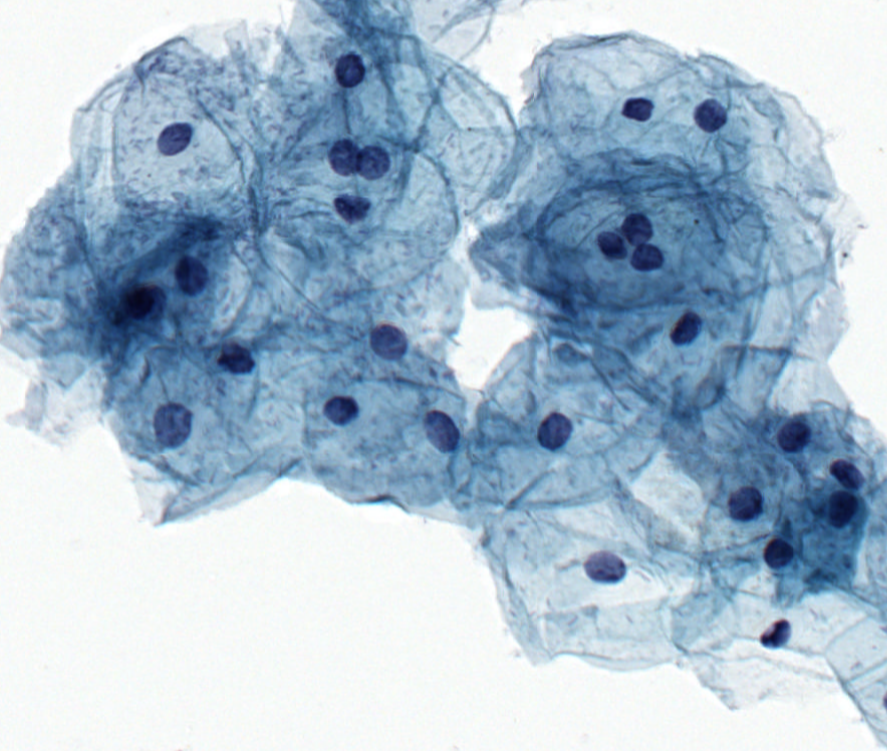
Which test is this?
Cervical cytology, Papanicolaou stain.
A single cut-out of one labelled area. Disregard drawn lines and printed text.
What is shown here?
Shift in flora suggestive of bacterial vaginosis. Category: organism.